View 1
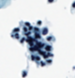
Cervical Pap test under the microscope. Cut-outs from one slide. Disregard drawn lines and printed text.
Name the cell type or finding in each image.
The finding here is neutrophil(s).
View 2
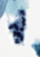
This shows neutrophil(s).
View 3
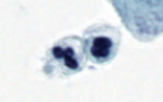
This shows neutrophil(s).
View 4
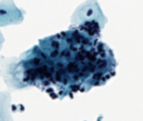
Neutrophil(s).
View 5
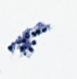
This shows neutrophil(s).